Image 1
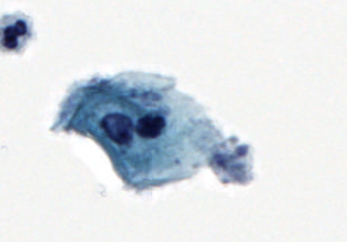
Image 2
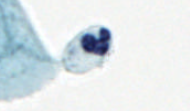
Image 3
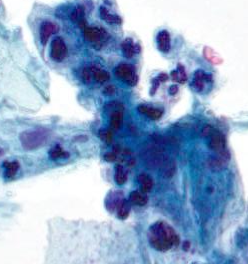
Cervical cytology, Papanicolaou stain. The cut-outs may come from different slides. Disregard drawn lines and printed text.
{"image_1": "intermediate squamous cell(s)", "image_2": "neutrophil(s)", "image_3": "endocervical cell(s)"}